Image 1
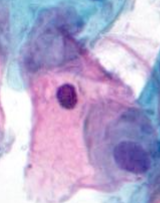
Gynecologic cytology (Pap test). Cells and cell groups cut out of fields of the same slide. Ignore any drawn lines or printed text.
Finding: atypical squamous cells of undetermined significance (ASC-US)
Category: epithelial cell abnormality, squamous
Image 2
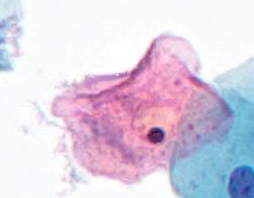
Finding: superficial squamous cell(s)
Category: normal cellular component
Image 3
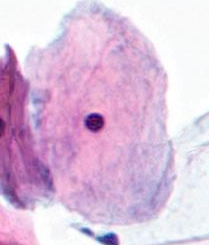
Finding: superficial squamous cell(s)
Category: normal cellular component
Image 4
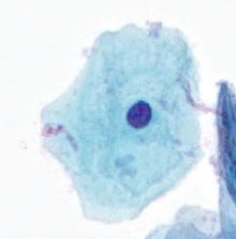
Finding: superficial squamous cell(s)
Category: normal cellular component
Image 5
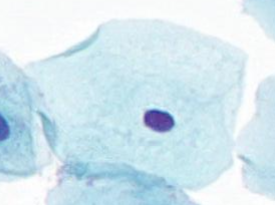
Finding: superficial squamous cell(s)
Category: normal cellular component
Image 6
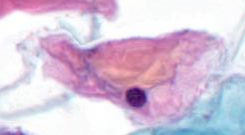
Finding: atypical squamous cells of undetermined significance (ASC-US)
Category: epithelial cell abnormality, squamous